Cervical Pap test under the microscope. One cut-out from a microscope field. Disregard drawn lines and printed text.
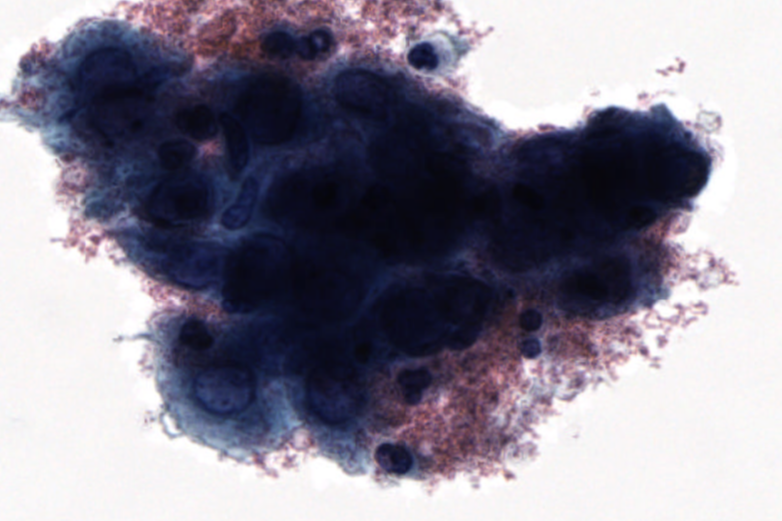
Read as cellular changes consistent with herpes simplex virus.